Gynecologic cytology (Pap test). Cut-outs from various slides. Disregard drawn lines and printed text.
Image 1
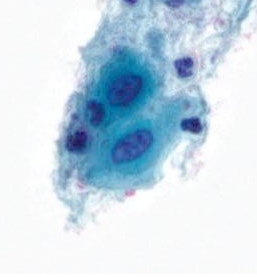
The finding here is squamous metaplasia.
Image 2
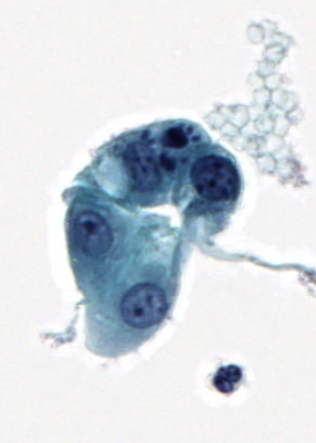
The finding here is squamous metaplasia.
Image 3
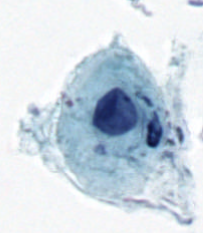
Seen here: parabasal cell(s) (category: normal cellular component).
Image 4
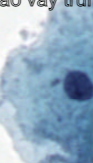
This shows intermediate squamous cell(s).
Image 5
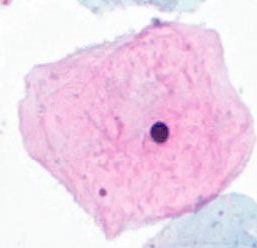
Read as superficial squamous cell(s).